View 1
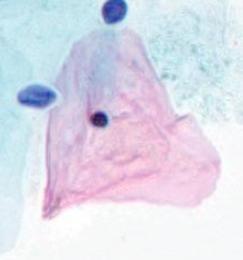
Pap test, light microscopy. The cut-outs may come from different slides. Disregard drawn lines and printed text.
Read as superficial squamous cell(s).
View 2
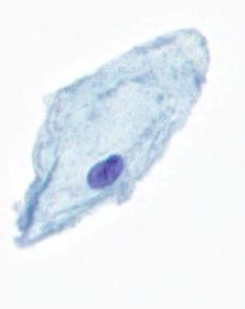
Intermediate squamous cell(s). Category: normal cellular component.
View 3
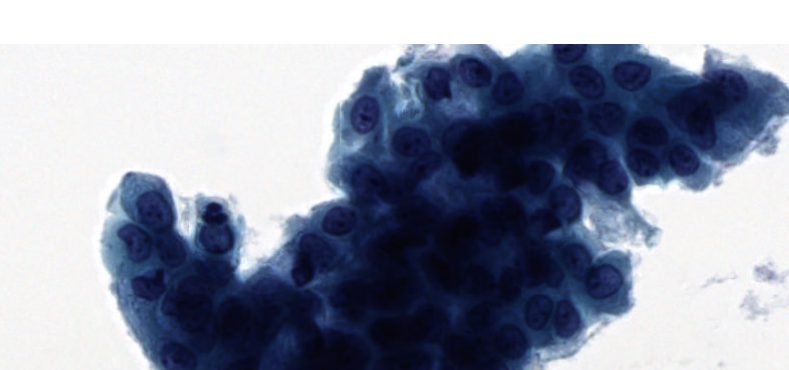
Endocervical cell(s). Category: normal cellular component.
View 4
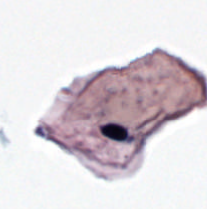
The finding here is superficial squamous cell(s).
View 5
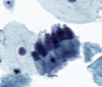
This shows endocervical cell(s).
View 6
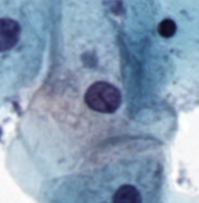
Intermediate squamous cell(s).